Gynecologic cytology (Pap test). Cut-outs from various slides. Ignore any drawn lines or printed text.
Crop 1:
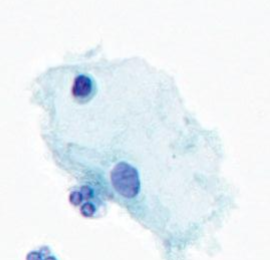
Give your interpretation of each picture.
Intermediate squamous cell(s).
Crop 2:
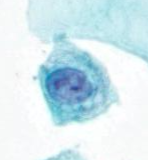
Low-grade squamous intraepithelial lesion (LSIL). Category: epithelial cell abnormality, squamous.
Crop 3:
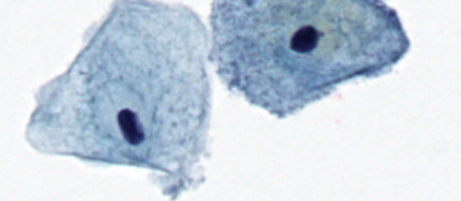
Interpretation: superficial squamous cell(s).
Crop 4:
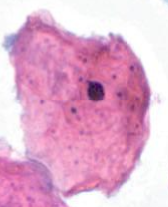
Read as superficial squamous cell(s).